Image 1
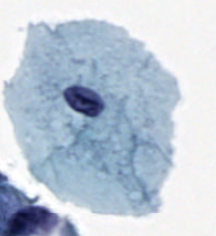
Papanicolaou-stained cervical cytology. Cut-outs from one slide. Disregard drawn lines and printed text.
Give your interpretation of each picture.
Seen here: intermediate squamous cell(s) (category: normal cellular component).
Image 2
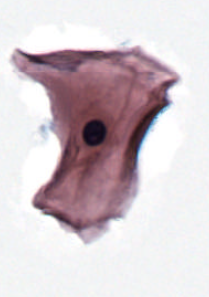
Seen here: superficial squamous cell(s) (category: normal cellular component).
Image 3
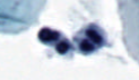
Interpretation: neutrophil(s).
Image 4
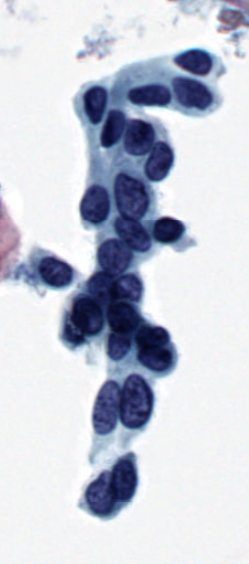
Interpretation: high-grade squamous intraepithelial lesion (HSIL).